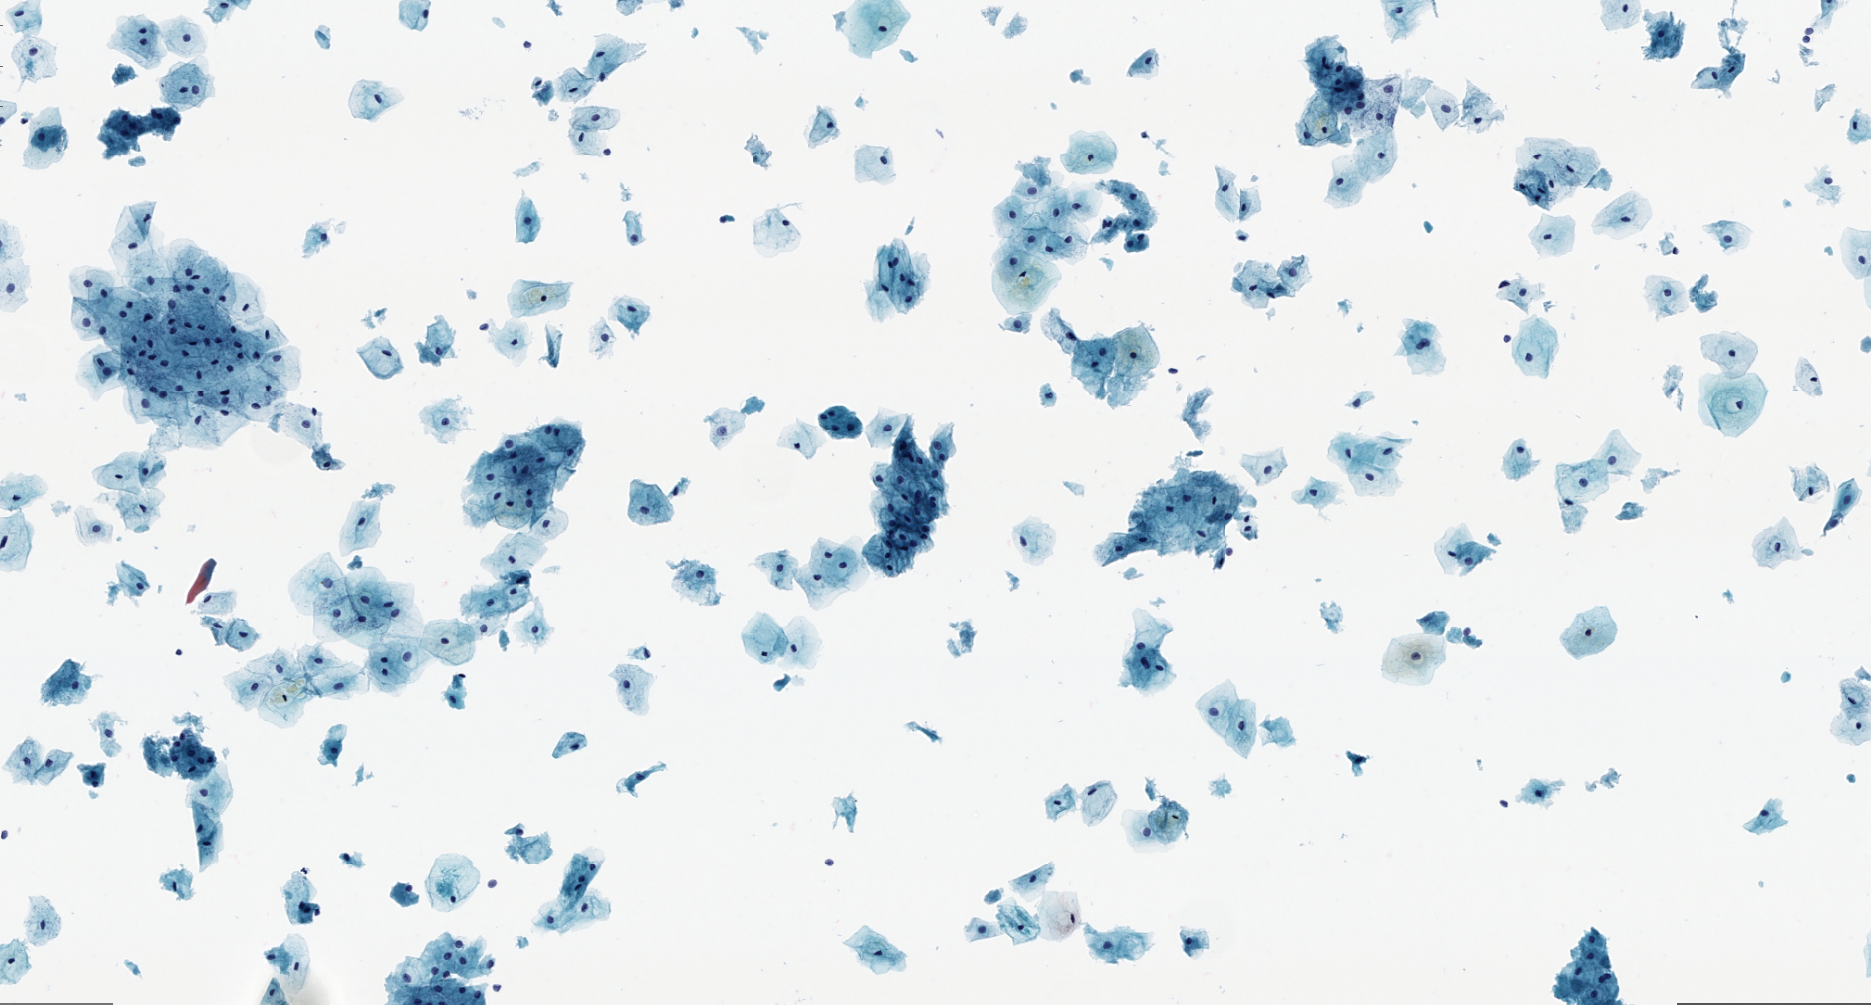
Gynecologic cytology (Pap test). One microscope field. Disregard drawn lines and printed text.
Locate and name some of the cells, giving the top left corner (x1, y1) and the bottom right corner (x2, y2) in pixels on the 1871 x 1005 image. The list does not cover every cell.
1. Superficial squamous cell(s): x1=712, y1=507, x2=885, y2=675
2. Intermediate squamous cell(s): x1=1490, y1=303, x2=1587, y2=390